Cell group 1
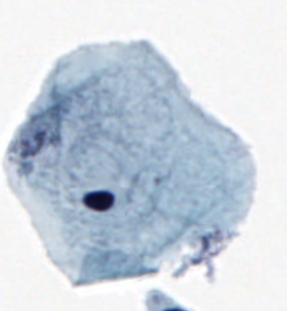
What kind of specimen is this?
Papanicolaou-stained cervical cytology.
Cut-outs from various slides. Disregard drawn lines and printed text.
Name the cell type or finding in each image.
Superficial squamous cell(s).
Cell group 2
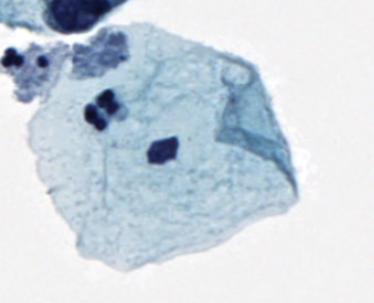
Superficial squamous cell(s).
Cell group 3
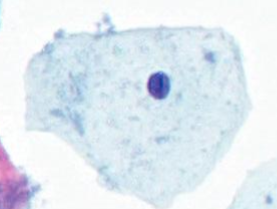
Interpretation: intermediate squamous cell(s).
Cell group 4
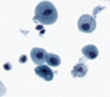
Squamous metaplasia. Category: non-neoplastic finding.
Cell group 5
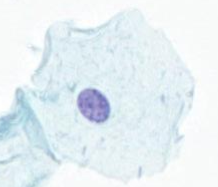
Intermediate squamous cell(s).
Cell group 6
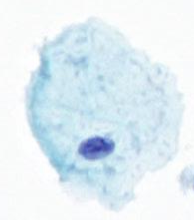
The finding here is intermediate squamous cell(s).